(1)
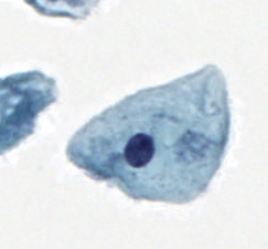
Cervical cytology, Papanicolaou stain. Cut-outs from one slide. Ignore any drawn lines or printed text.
Finding: intermediate squamous cell(s)
Category: normal cellular component
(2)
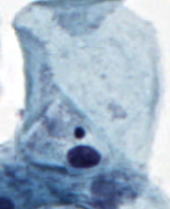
Finding: superficial squamous cell(s)
Category: normal cellular component
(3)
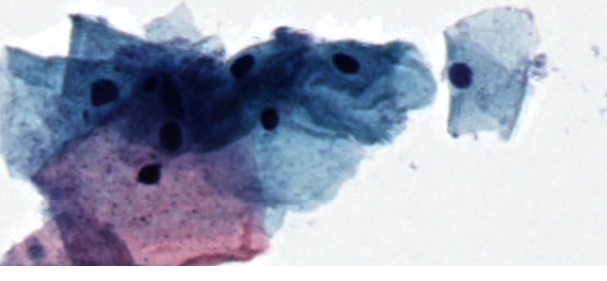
Finding: superficial squamous cell(s)
Category: normal cellular component
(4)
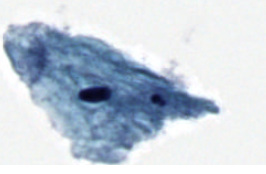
Finding: superficial squamous cell(s)
Category: normal cellular component
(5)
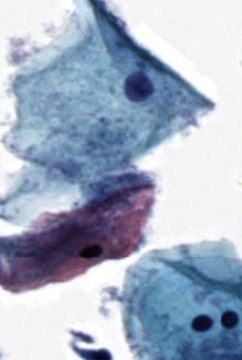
Finding: superficial squamous cell(s)
Category: normal cellular component
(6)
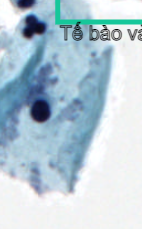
Finding: superficial squamous cell(s)
Category: normal cellular component